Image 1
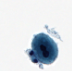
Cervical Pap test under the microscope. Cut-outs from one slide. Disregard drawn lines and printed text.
Seen here: parabasal cell(s) (category: normal cellular component).
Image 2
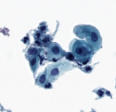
Parabasal cell(s).
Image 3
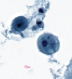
Interpretation: parabasal cell(s).
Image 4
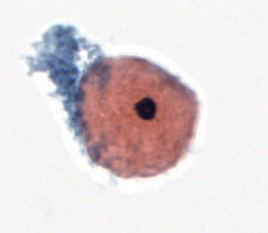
Superficial squamous cell(s). Category: normal cellular component.
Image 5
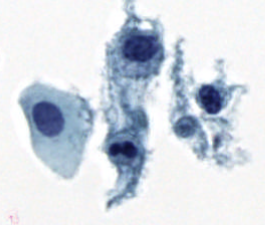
Squamous metaplasia.
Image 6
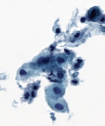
The finding here is parabasal cell(s).